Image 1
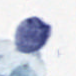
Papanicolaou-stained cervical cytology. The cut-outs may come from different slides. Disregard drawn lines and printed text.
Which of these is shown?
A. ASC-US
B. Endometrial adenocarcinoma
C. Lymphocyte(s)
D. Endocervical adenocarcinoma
C. Lymphocyte(s)
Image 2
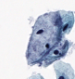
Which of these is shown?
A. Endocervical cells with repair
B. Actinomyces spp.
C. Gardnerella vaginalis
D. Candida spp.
C. Gardnerella vaginalis
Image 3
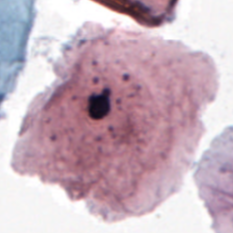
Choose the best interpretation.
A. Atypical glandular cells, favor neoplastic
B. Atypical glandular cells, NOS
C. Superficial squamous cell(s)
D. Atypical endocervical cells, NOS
C. Superficial squamous cell(s)